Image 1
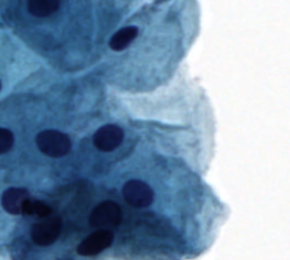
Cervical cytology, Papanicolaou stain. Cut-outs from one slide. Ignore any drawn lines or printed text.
This shows intermediate squamous cell(s).
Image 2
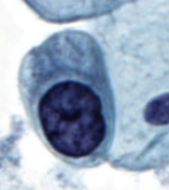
Interpretation: HSIL.
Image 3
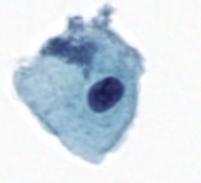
Interpretation: intermediate squamous cell(s).